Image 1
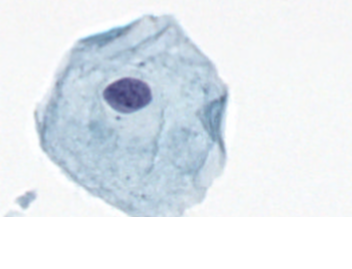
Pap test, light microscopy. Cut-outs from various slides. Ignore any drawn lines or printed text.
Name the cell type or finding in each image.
Intermediate squamous cell(s).
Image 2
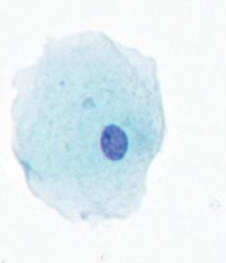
Seen here: intermediate squamous cell(s) (category: normal cellular component).
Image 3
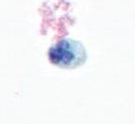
This shows neutrophil(s).
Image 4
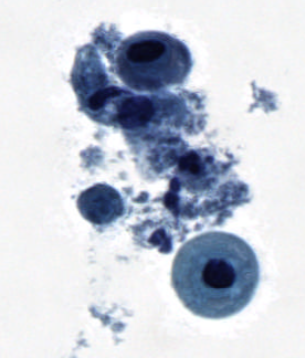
Parabasal cell(s). Category: normal cellular component.
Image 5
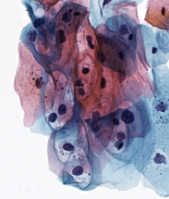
Low-grade squamous intraepithelial lesion (LSIL). Category: epithelial cell abnormality, squamous.
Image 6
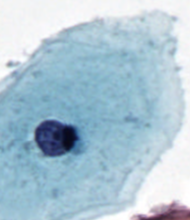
This shows intermediate squamous cell(s).